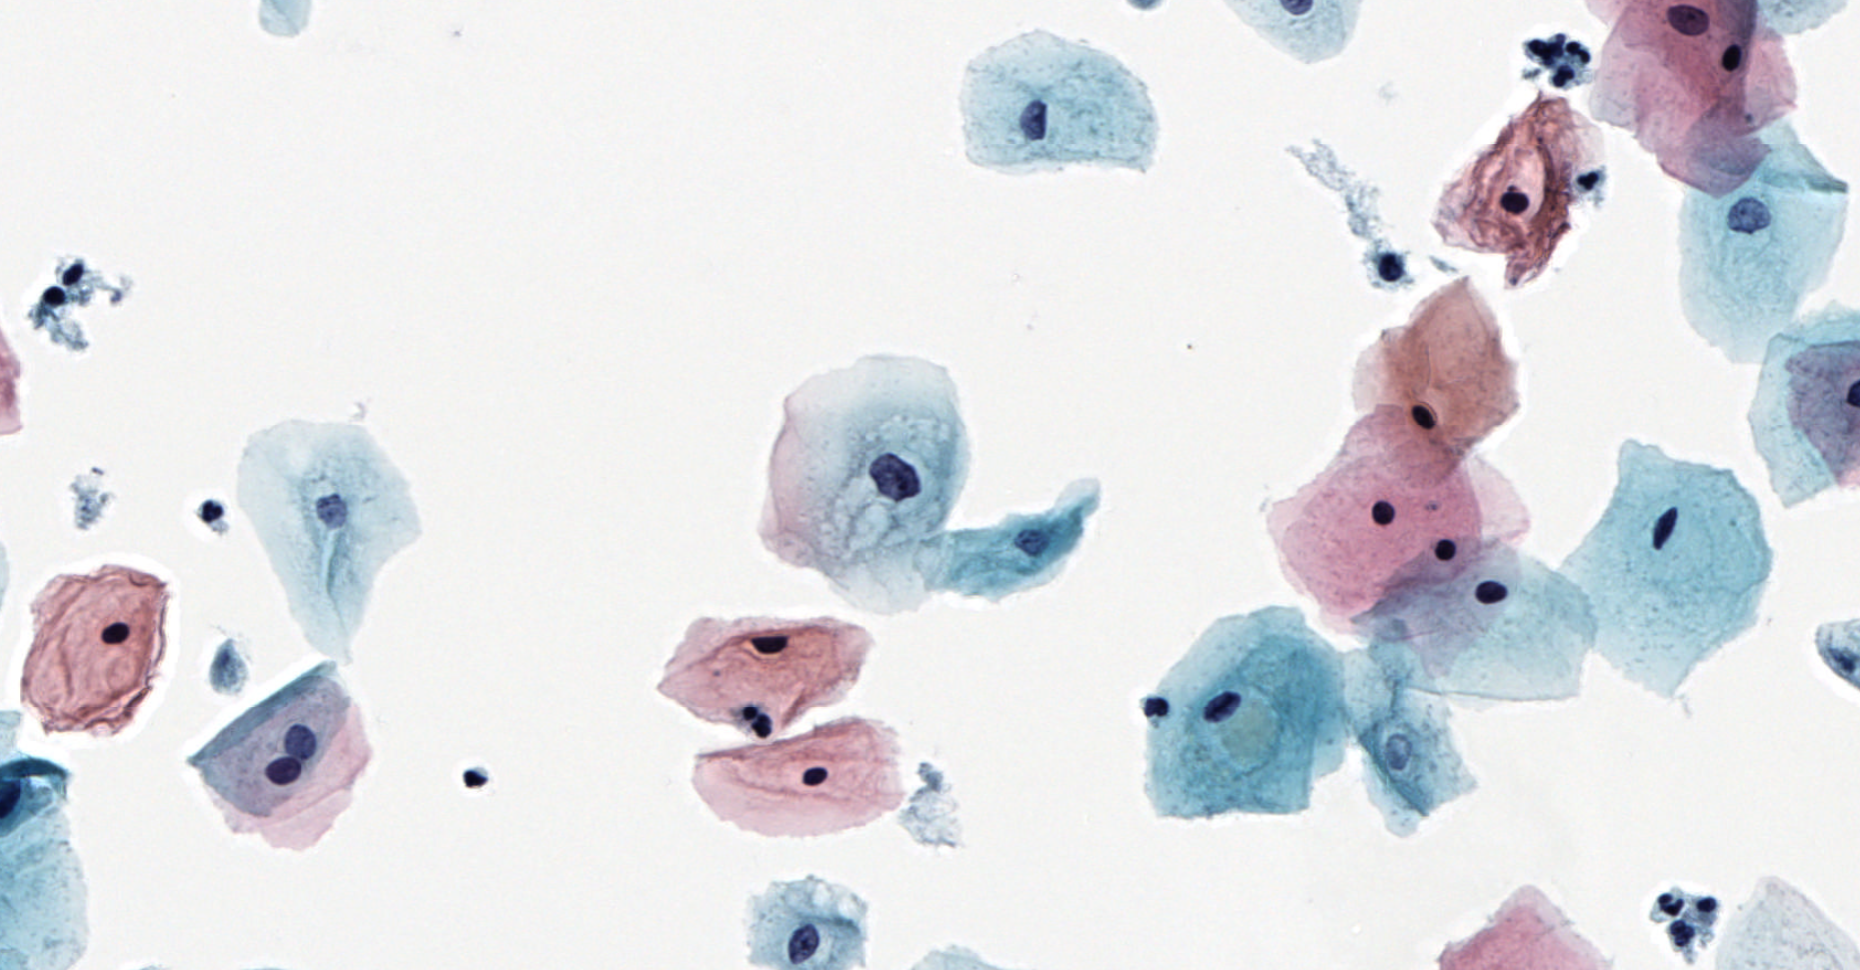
Pap test, light microscopy.
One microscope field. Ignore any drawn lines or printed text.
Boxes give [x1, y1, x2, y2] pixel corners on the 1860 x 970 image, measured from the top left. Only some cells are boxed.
Superficial squamous cell(s) at [11, 554, 197, 762]
Intermediate squamous cell(s) at [192, 685, 423, 896]
Intermediate squamous cell(s) at [222, 430, 450, 656]
Superficial squamous cell(s) at [661, 703, 934, 880]
Squamous cell(s) with repair at [751, 339, 1099, 590]
Intermediate squamous cell(s) at [955, 0, 1201, 226]
Intermediate squamous cell(s) at [1093, 608, 1376, 857]
Superficial squamous cell(s) at [1258, 362, 1550, 602]
Superficial squamous cell(s) at [1403, 63, 1615, 301]
Superficial squamous cell(s) at [1561, 423, 1805, 703]
Neutrophil(s) at [1615, 869, 1762, 970]
Intermediate squamous cell(s) at [1631, 106, 1860, 357]